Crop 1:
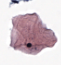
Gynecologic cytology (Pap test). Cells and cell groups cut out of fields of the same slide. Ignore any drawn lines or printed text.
Finding: superficial squamous cell(s)
Category: normal cellular component
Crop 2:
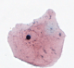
Finding: superficial squamous cell(s)
Category: normal cellular component
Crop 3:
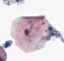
Finding: superficial squamous cell(s)
Category: normal cellular component
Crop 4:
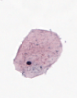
Finding: superficial squamous cell(s)
Category: normal cellular component